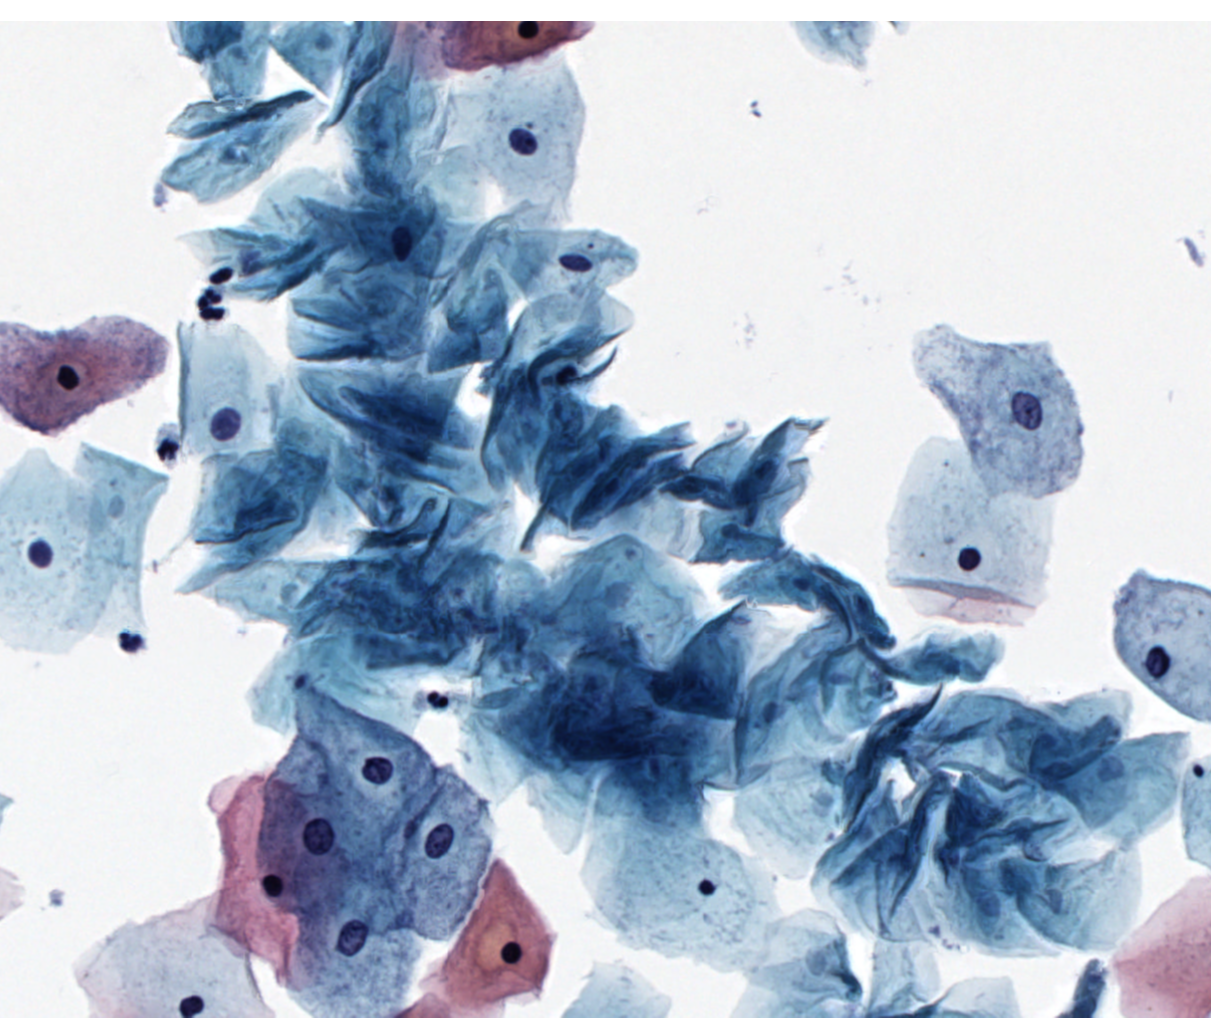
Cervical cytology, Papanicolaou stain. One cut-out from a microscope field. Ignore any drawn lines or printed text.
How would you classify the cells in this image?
Candida spp.